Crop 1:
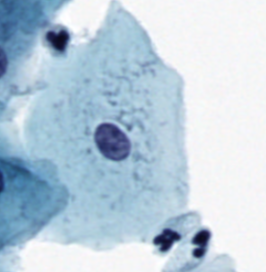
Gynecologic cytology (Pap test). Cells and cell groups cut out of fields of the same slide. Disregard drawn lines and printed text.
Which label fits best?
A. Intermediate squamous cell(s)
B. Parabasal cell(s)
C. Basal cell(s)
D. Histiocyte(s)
A. Intermediate squamous cell(s)
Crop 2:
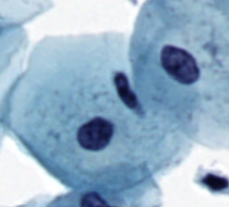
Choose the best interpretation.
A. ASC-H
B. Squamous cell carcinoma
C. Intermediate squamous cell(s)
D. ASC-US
C. Intermediate squamous cell(s)
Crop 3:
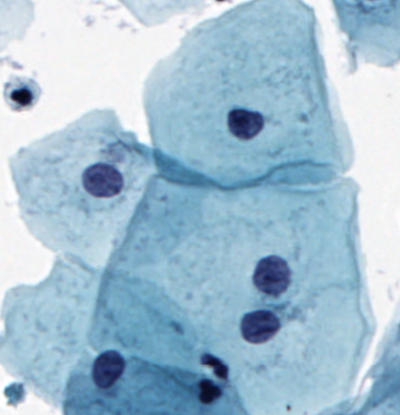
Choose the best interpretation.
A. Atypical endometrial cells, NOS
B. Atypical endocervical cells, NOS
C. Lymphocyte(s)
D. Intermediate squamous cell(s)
D. Intermediate squamous cell(s)